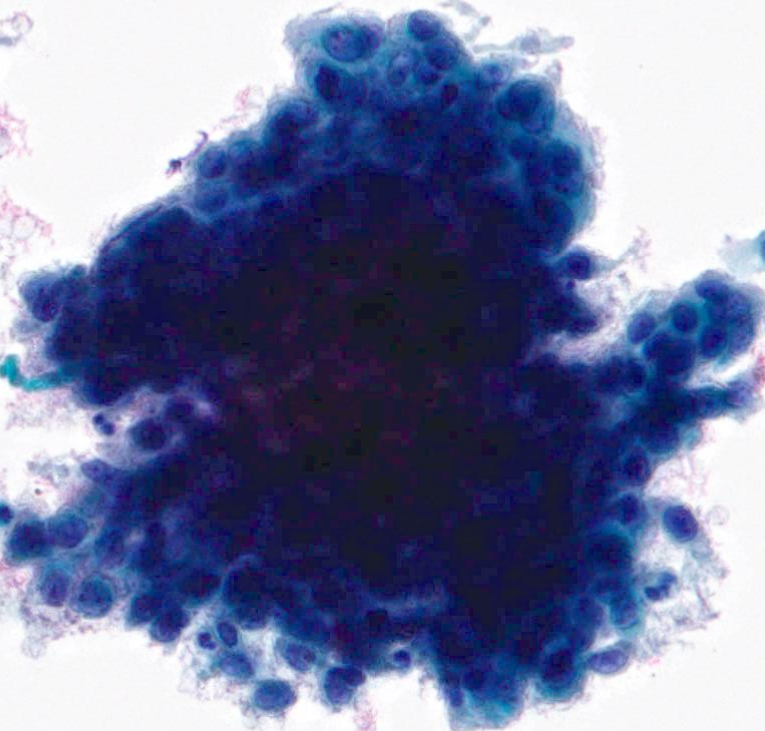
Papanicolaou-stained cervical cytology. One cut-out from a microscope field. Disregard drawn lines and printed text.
Read as high-grade squamous intraepithelial lesion (HSIL).